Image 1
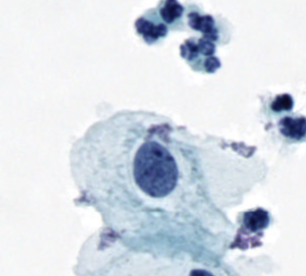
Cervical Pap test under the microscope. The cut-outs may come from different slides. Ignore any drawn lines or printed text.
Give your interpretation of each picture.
Read as squamous metaplasia.
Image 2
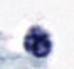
Read as polymorphonuclear neutrophil(s).